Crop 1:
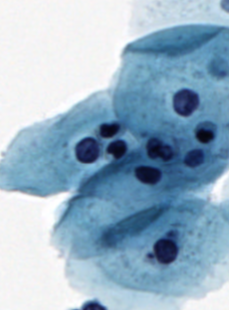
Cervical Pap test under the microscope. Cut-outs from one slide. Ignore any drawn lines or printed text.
Seen here: intermediate squamous cell(s) (category: normal cellular component).
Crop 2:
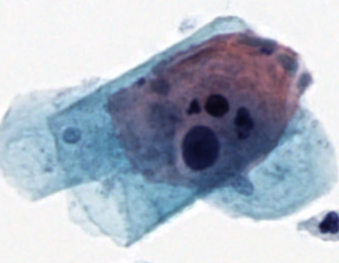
Squamous cell(s) with repair. Category: non-neoplastic finding.
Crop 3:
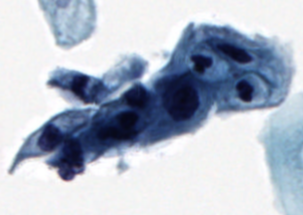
Interpretation: ASC-US.
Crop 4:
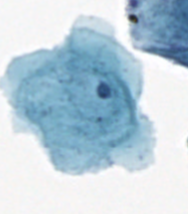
Read as superficial squamous cell(s).
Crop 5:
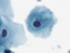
Seen here: squamous metaplasia (category: non-neoplastic finding).